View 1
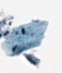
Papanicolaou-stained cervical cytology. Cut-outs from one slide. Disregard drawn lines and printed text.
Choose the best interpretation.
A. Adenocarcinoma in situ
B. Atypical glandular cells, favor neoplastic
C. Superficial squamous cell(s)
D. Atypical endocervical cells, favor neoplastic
C. Superficial squamous cell(s)
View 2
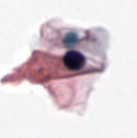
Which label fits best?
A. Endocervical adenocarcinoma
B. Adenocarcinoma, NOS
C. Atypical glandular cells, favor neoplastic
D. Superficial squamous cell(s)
D. Superficial squamous cell(s)
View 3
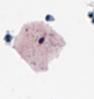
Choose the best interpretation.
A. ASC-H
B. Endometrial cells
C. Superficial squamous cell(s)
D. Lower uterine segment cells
C. Superficial squamous cell(s)